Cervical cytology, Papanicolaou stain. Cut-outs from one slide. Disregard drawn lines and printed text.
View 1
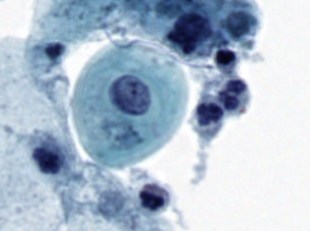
Read as squamous metaplasia.
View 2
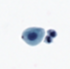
The finding here is squamous metaplasia.
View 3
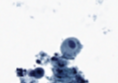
Squamous metaplasia.
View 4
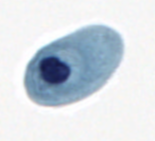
Seen here: squamous metaplasia (category: non-neoplastic finding).
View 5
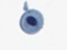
Squamous metaplasia.
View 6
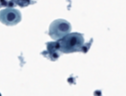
Squamous metaplasia.